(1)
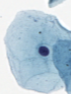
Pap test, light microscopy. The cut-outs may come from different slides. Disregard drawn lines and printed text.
Finding: intermediate squamous cell(s)
Category: normal cellular component
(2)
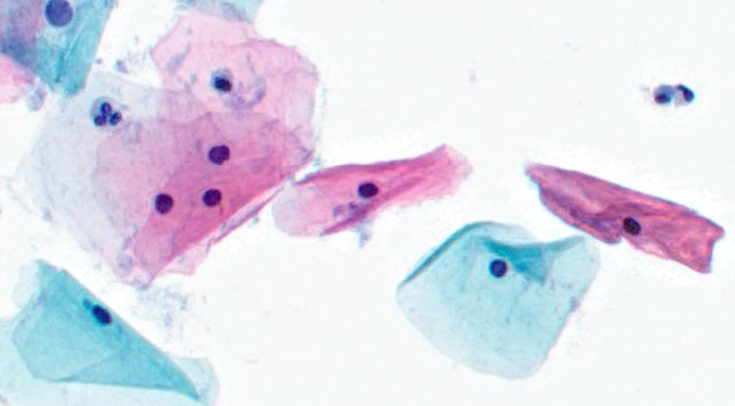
Finding: superficial squamous cell(s)
Category: normal cellular component
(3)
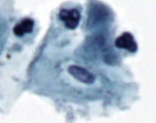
Finding: squamous cell(s) with a perinuclear halo
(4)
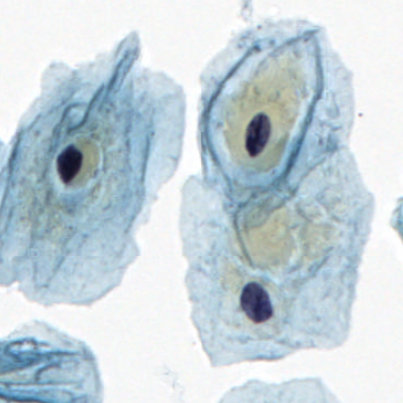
Finding: intermediate squamous cell(s)
Category: normal cellular component
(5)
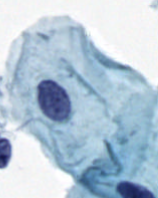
Finding: intermediate squamous cell(s)
Category: normal cellular component